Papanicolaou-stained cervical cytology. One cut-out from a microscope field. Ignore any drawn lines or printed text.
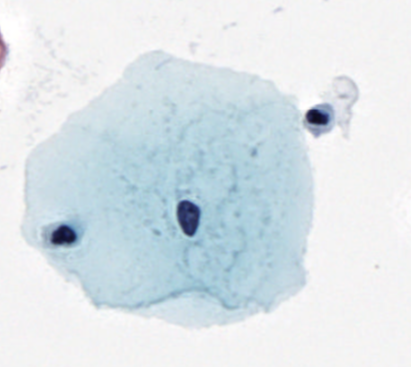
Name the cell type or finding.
This shows superficial squamous cell(s).